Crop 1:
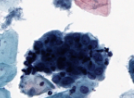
Gynecologic cytology (Pap test).
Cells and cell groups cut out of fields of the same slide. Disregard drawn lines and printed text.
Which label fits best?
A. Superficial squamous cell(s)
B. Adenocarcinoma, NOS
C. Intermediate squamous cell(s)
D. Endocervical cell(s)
D. Endocervical cell(s)
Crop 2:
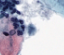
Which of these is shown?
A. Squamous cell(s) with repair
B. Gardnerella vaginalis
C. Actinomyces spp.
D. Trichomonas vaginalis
D. Trichomonas vaginalis